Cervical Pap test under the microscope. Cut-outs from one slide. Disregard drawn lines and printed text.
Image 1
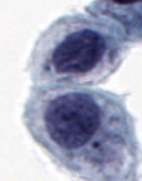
Read as HSIL.
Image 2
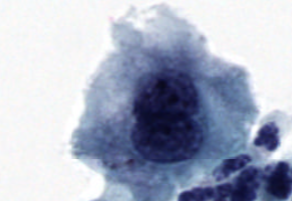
Low-grade squamous intraepithelial lesion (LSIL).